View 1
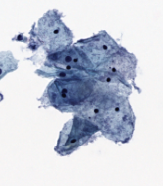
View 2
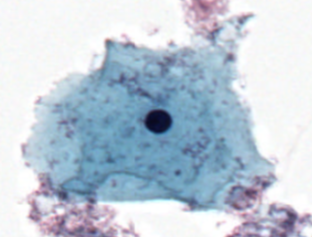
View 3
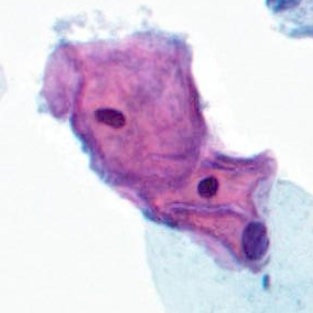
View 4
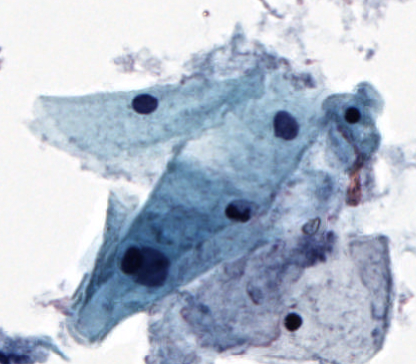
Cervical Pap test under the microscope.
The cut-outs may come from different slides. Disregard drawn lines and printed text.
View 1: Gardnerella vaginalis (shift in flora suggestive of bacterial vaginosis)
View 2: superficial squamous cell(s)
View 3: superficial squamous cell(s)
View 4: intermediate squamous cell(s)